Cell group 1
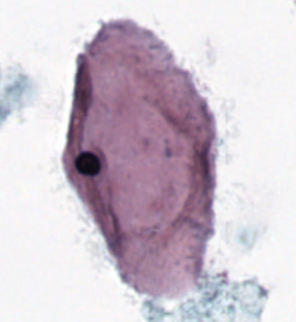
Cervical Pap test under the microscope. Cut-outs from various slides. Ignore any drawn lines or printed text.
Seen here: superficial squamous cell(s) (category: normal cellular component).
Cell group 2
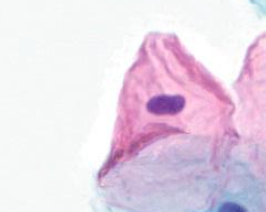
Superficial squamous cell(s). Category: normal cellular component.
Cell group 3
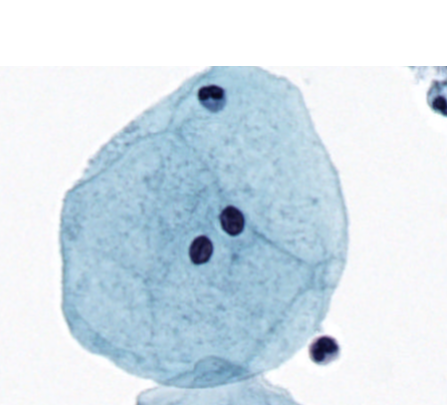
The finding here is intermediate squamous cell(s).
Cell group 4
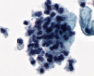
The finding here is polymorphonuclear neutrophil(s).
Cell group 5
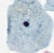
Superficial squamous cell(s).